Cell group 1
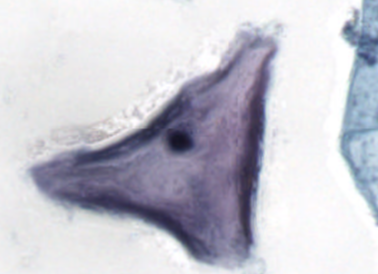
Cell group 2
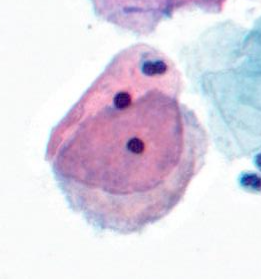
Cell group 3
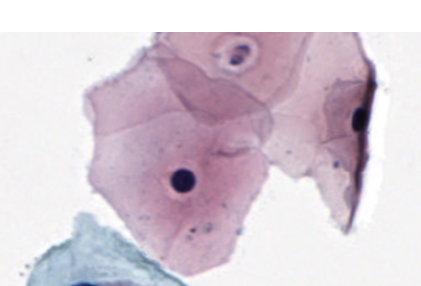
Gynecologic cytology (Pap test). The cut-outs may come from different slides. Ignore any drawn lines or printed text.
{"cell_group_1": "superficial squamous cell(s)", "cell_group_2": "superficial squamous cell(s)", "cell_group_3": "superficial squamous cell(s)"}